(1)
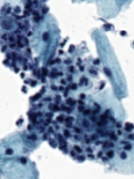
Pap test, light microscopy.
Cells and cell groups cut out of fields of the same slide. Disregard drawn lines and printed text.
Read as polymorphonuclear neutrophil(s).
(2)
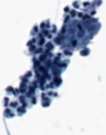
The finding here is polymorphonuclear neutrophil(s).
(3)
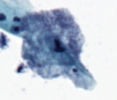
The finding here is shift in flora suggestive of bacterial vaginosis.
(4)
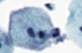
Shift in flora suggestive of bacterial vaginosis. Category: organism.
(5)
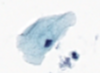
The finding here is superficial squamous cell(s).